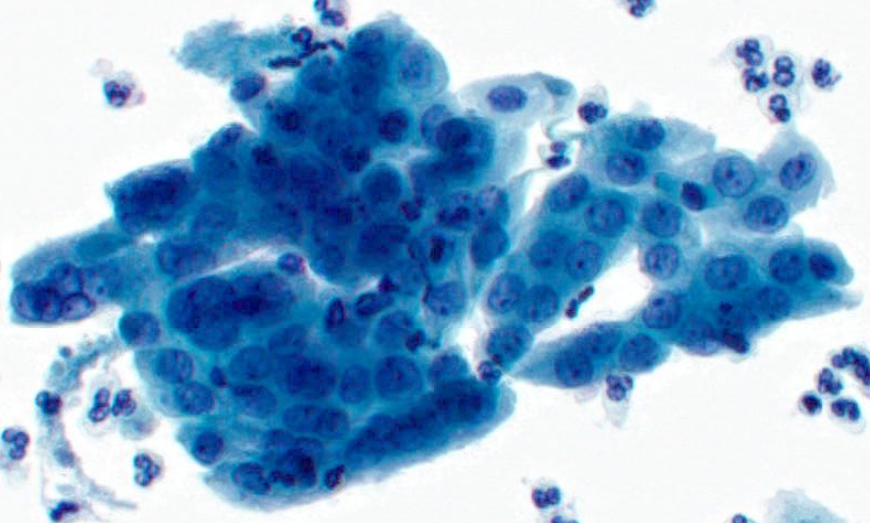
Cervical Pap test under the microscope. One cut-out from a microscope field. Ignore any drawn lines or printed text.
{"finding": "squamous metaplasia", "category": "non-neoplastic finding"}